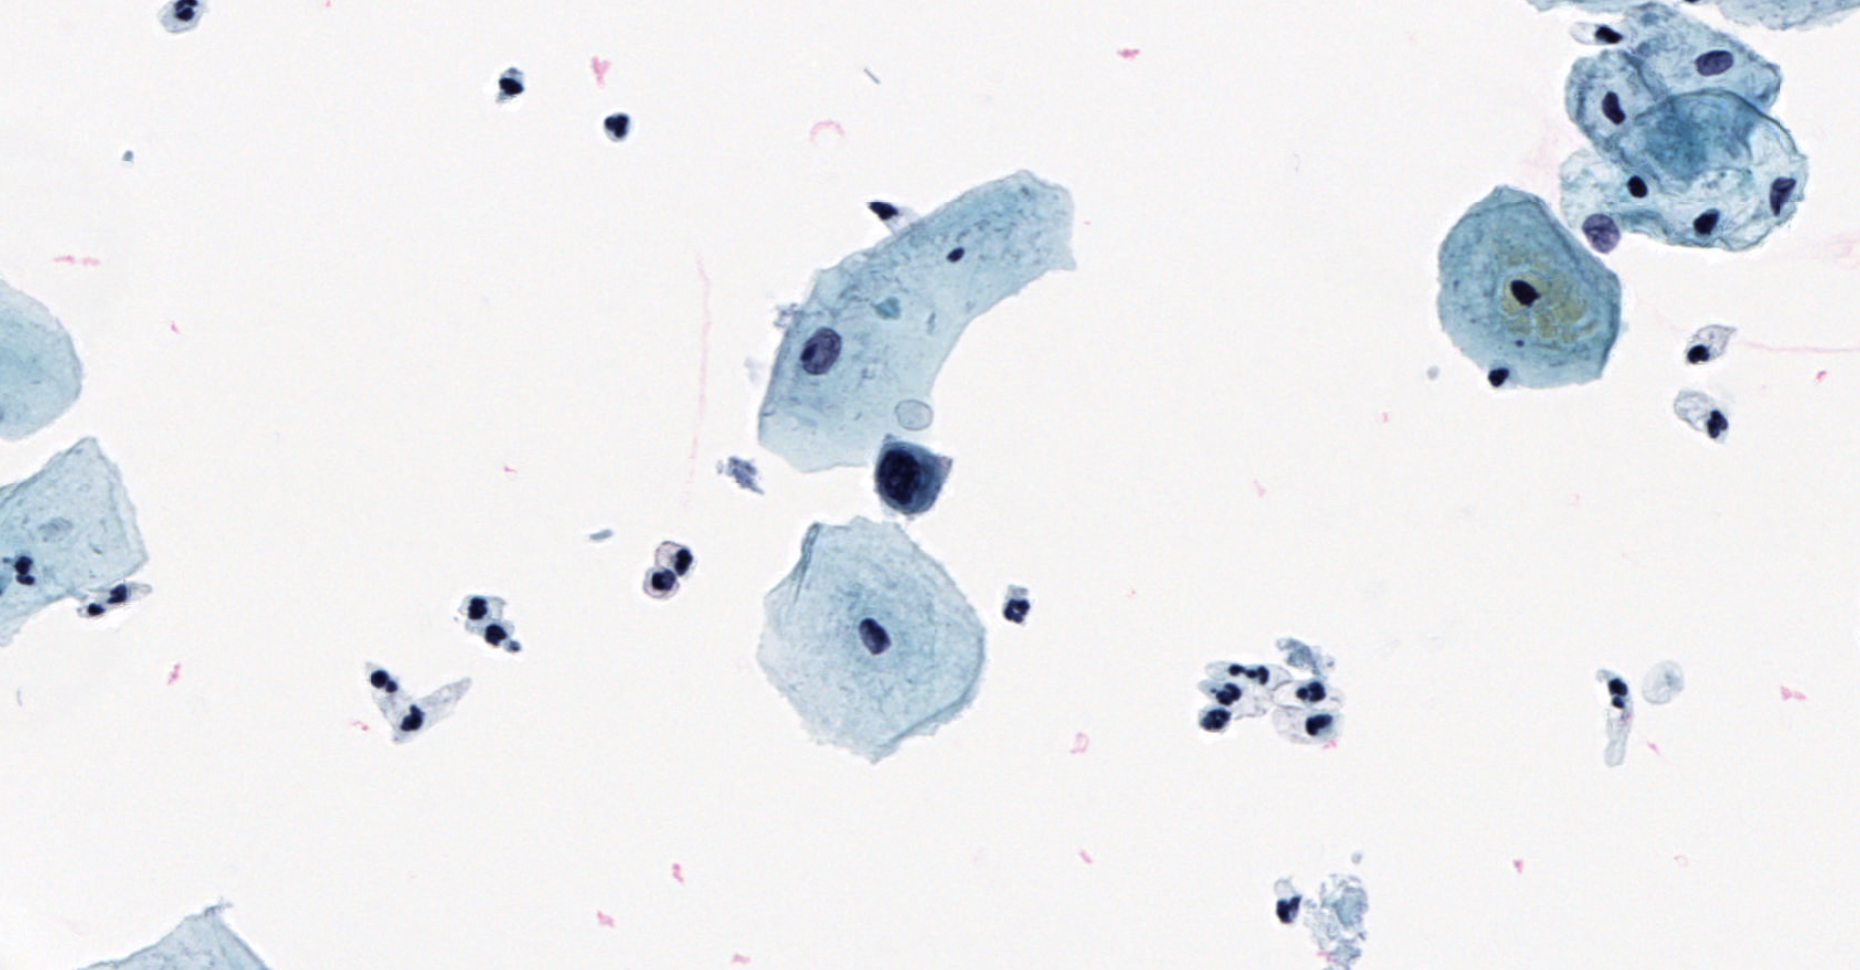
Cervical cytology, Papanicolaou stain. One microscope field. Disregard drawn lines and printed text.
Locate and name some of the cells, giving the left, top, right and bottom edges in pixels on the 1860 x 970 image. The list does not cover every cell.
1. Intermediate squamous cell(s): left=634, top=187, right=1051, bottom=449
2. Intermediate squamous cell(s): left=693, top=512, right=1099, bottom=781
3. ASC-H: left=841, top=399, right=992, bottom=549
4. Pregnancy-associated change: left=1396, top=178, right=1641, bottom=414
5. Intermediate squamous cell(s): left=1506, top=0, right=1823, bottom=241